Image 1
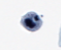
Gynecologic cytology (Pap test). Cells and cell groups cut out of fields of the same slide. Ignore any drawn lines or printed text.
ASC-H. Category: epithelial cell abnormality, squamous.
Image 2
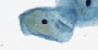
Seen here: pregnancy-associated change (category: non-neoplastic finding).
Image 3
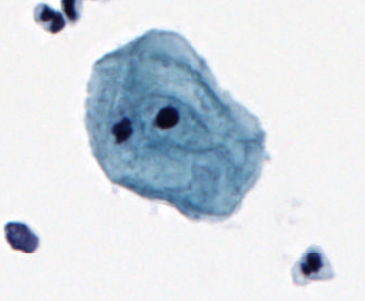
The finding here is intermediate squamous cell(s).